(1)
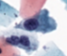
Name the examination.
Papanicolaou-stained cervical cytology.
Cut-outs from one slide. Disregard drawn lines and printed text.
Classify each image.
Interpretation: HSIL.
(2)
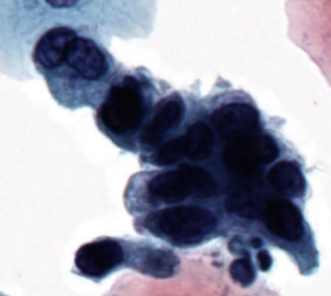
The finding here is HSIL.
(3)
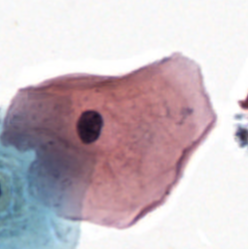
The finding here is superficial squamous cell(s).
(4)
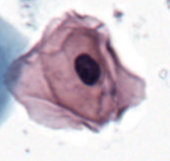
Superficial squamous cell(s). Category: normal cellular component.
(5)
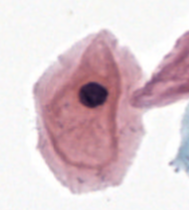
Interpretation: ASC-US.